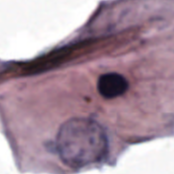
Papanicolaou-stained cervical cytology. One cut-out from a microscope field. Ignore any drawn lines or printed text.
Finding: superficial squamous cell(s)
Category: normal cellular component